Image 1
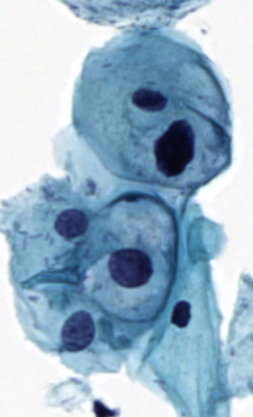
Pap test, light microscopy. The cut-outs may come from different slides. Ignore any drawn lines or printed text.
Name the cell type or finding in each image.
This shows LSIL.
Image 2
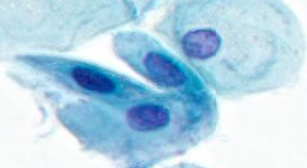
Seen here: squamous metaplasia (category: non-neoplastic finding).